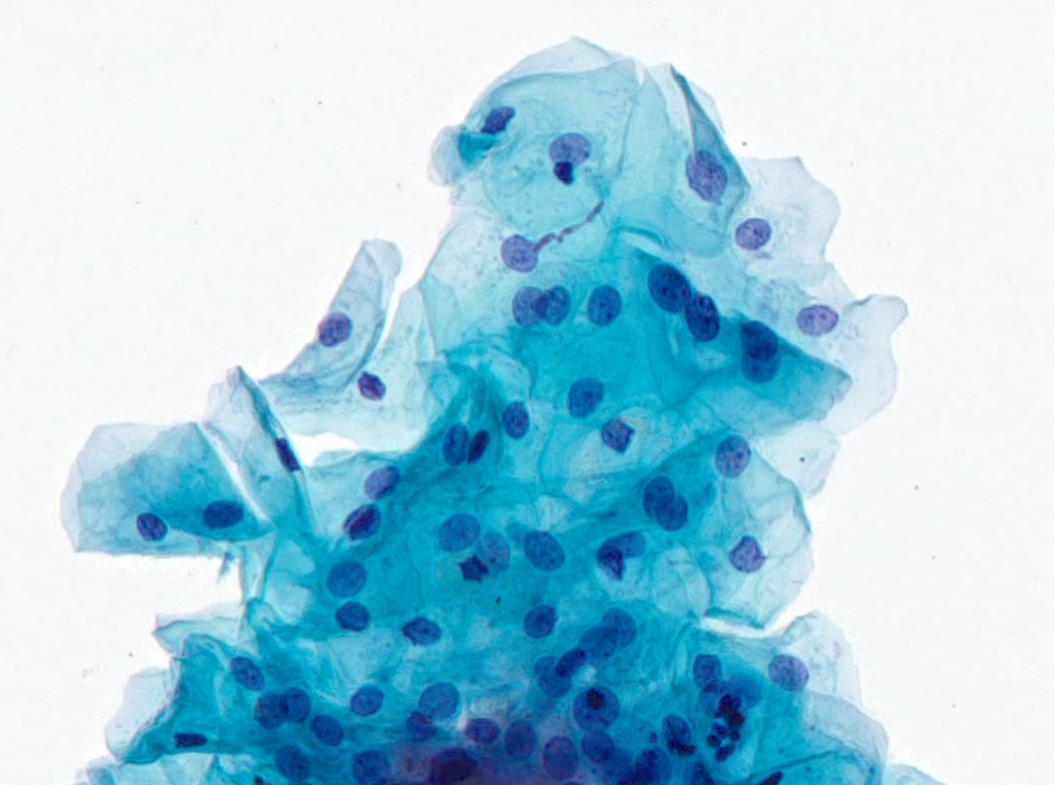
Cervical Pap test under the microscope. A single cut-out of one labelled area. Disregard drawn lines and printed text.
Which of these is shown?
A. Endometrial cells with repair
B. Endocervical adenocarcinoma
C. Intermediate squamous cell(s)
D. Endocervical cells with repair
C. Intermediate squamous cell(s)